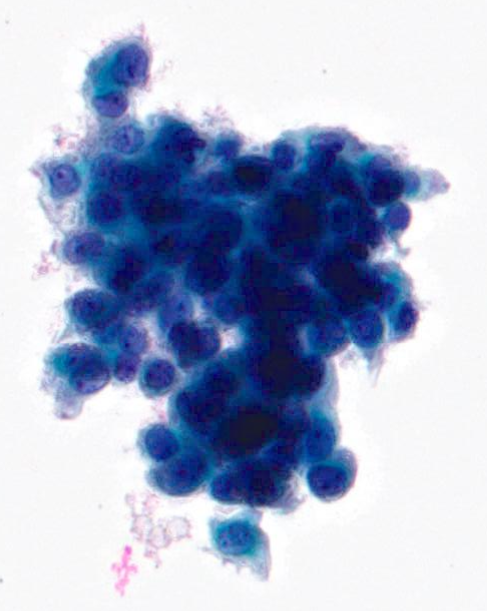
Pap test, light microscopy.
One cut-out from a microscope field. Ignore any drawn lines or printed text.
{"finding": "HSIL", "category": "epithelial cell abnormality, squamous"}